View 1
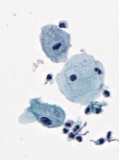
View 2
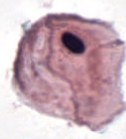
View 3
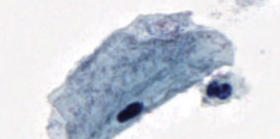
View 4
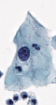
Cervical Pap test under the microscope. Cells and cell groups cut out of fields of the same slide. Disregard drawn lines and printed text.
View 1: intermediate squamous cell(s)
View 2: superficial squamous cell(s)
View 3: intermediate squamous cell(s)
View 4: ASC-US